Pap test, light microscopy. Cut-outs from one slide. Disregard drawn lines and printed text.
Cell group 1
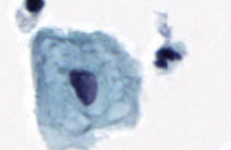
Seen here: intermediate squamous cell(s) (category: normal cellular component).
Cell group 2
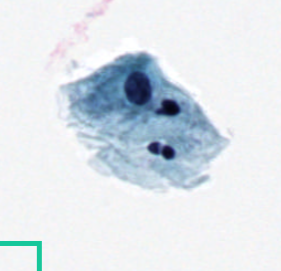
This shows intermediate squamous cell(s).
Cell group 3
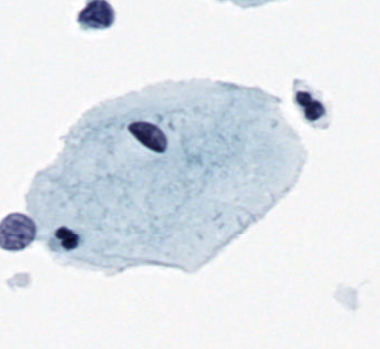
Seen here: intermediate squamous cell(s) (category: normal cellular component).
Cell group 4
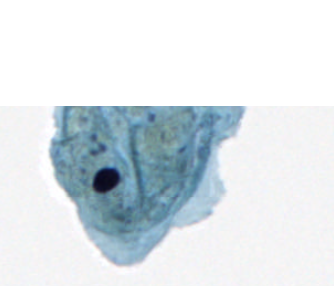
Interpretation: pregnancy-associated change.
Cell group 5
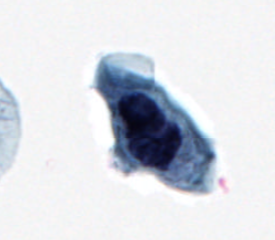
High-grade squamous intraepithelial lesion (HSIL).
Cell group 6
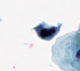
Read as atypical squamous cells, cannot exclude HSIL (ASC-H).
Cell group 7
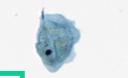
The finding here is pregnancy-associated change.
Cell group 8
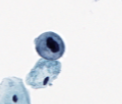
The finding here is high-grade squamous intraepithelial lesion (HSIL).